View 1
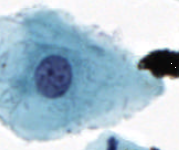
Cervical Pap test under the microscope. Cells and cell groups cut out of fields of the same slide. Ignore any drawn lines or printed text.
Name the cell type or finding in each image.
Interpretation: intermediate squamous cell(s).
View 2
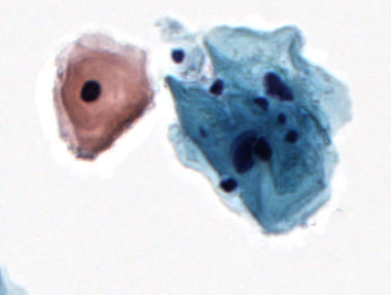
ASC-US. Category: epithelial cell abnormality, squamous.
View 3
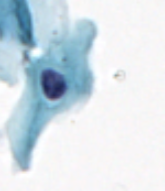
Intermediate squamous cell(s).
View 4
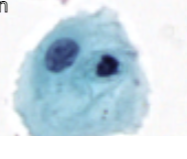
Seen here: intermediate squamous cell(s) (category: normal cellular component).